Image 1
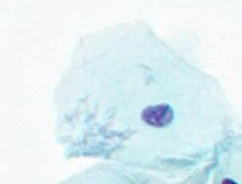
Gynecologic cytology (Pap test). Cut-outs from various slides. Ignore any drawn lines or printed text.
Interpretation: intermediate squamous cell(s).
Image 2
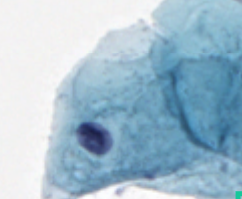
The finding here is intermediate squamous cell(s).
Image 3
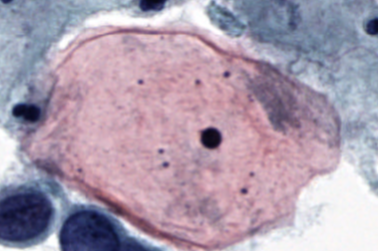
Seen here: superficial squamous cell(s) (category: normal cellular component).
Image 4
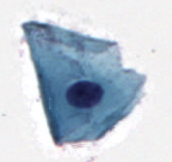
Intermediate squamous cell(s).
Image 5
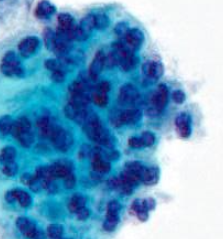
The finding here is polymorphonuclear neutrophil(s).
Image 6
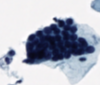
Interpretation: endocervical glandular cell(s).